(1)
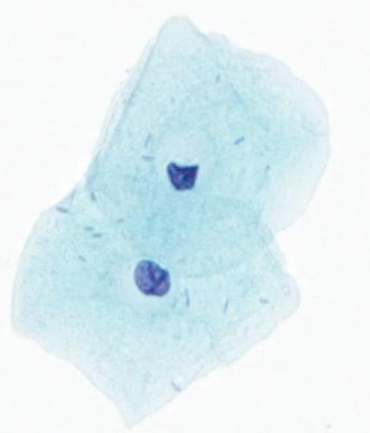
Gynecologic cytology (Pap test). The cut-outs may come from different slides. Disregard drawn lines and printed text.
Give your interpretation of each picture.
Superficial squamous cell(s).
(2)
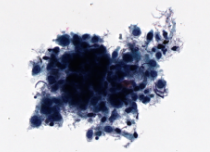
Atypical squamous cells, cannot exclude HSIL (ASC-H). Category: epithelial cell abnormality, squamous.
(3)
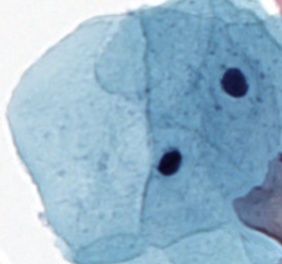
The finding here is superficial squamous cell(s).